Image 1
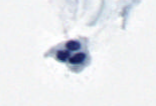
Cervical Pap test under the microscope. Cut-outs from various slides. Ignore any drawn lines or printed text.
This shows polymorphonuclear neutrophil(s).
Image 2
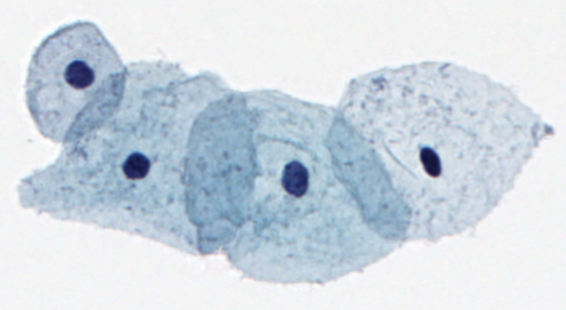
Superficial squamous cell(s). Category: normal cellular component.
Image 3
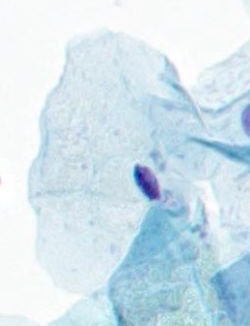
The finding here is ASC-US.
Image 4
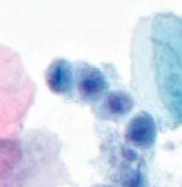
Trichomonas vaginalis.